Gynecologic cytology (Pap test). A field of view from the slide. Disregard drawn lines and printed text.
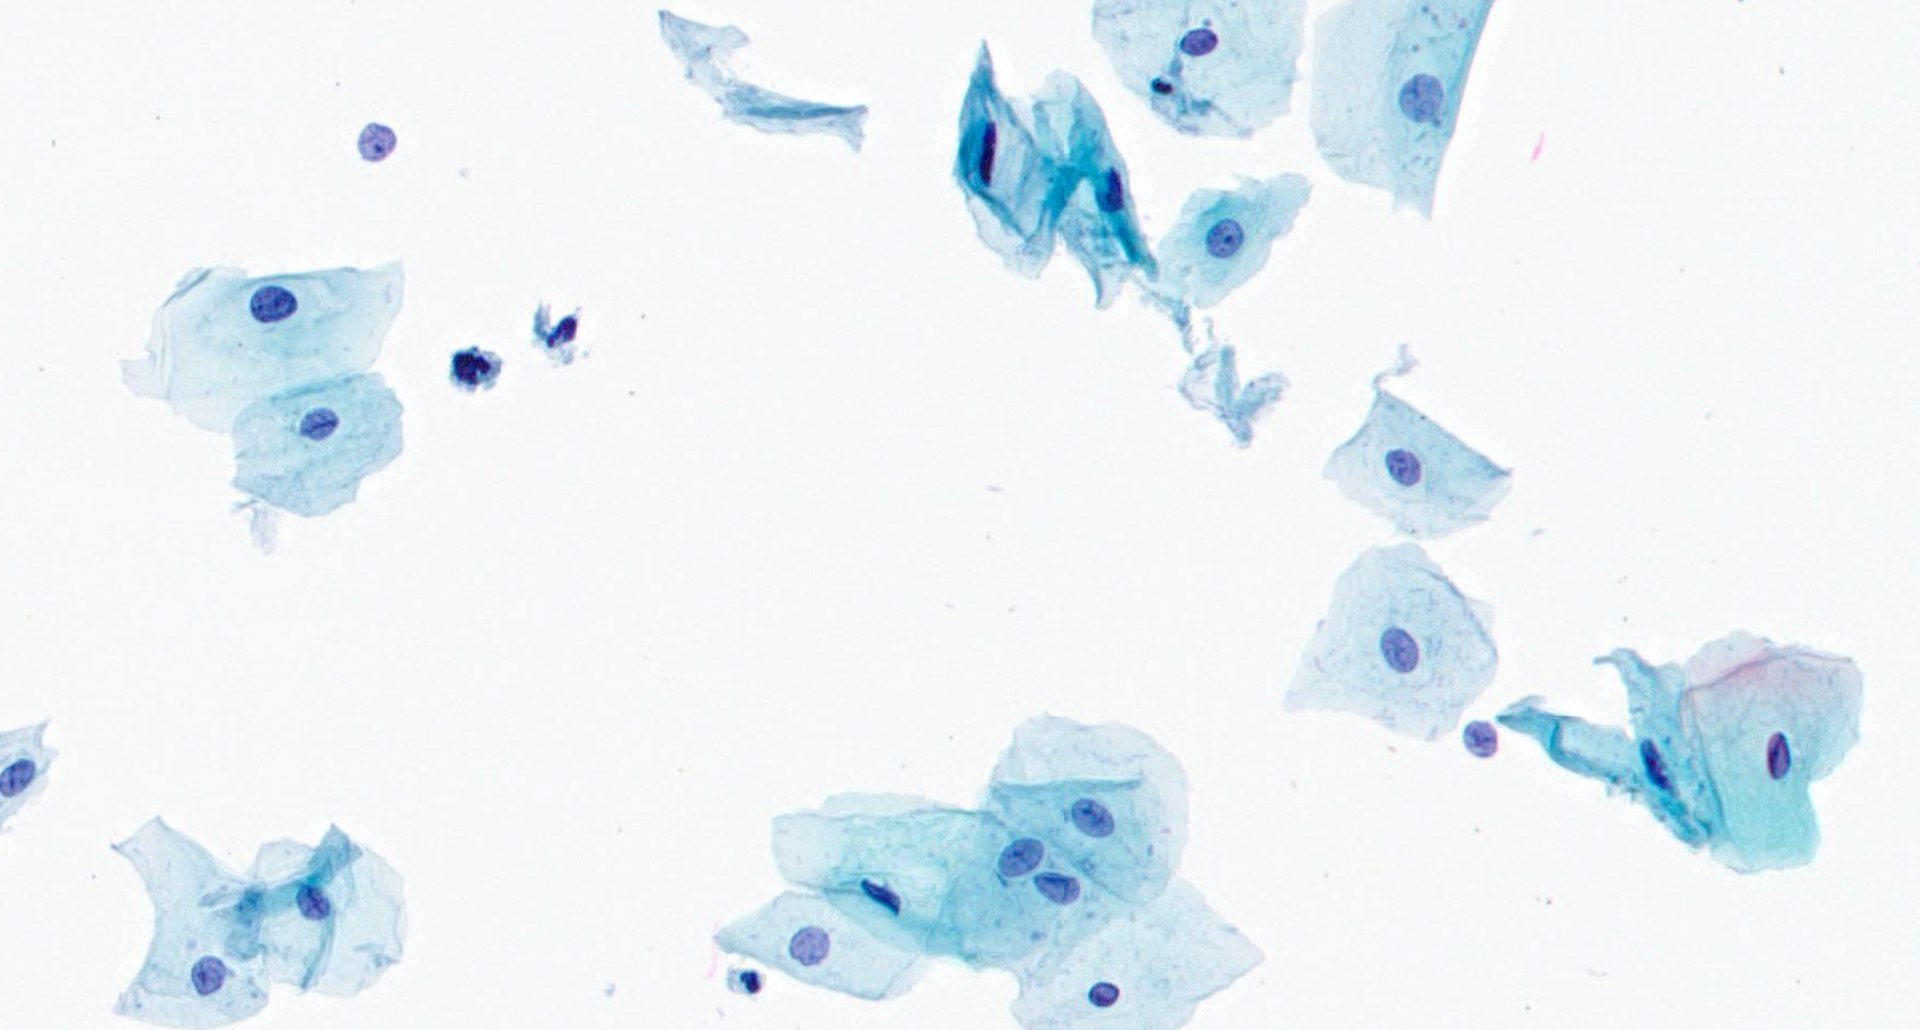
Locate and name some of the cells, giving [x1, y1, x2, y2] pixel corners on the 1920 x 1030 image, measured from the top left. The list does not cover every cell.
- [45, 787, 442, 1030]: intermediate squamous cell(s)
- [79, 248, 447, 525]: intermediate squamous cell(s)
- [683, 699, 1275, 1030]: intermediate squamous cell(s)
- [1238, 349, 1561, 769]: intermediate squamous cell(s)
- [1509, 606, 1879, 891]: intermediate squamous cell(s)